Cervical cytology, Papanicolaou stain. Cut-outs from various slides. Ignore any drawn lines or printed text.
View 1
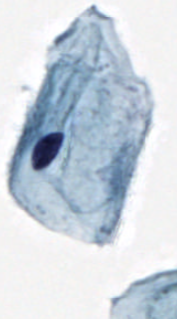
This shows intermediate squamous cell(s).
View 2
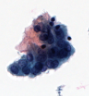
High-grade squamous intraepithelial lesion (HSIL). Category: epithelial cell abnormality, squamous.
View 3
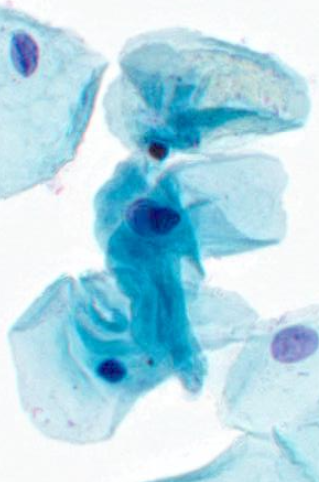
This shows superficial squamous cell(s).
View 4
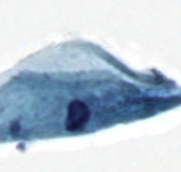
This shows superficial squamous cell(s).
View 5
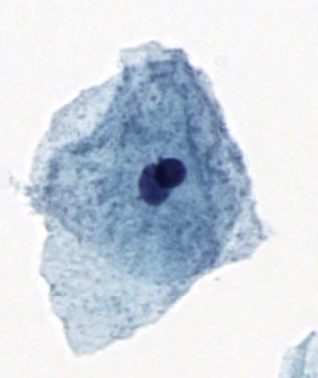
The finding here is Gardnerella vaginalis.
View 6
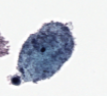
Read as Gardnerella vaginalis.